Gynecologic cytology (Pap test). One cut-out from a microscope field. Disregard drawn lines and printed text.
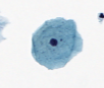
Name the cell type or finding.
The finding here is superficial squamous cell(s).